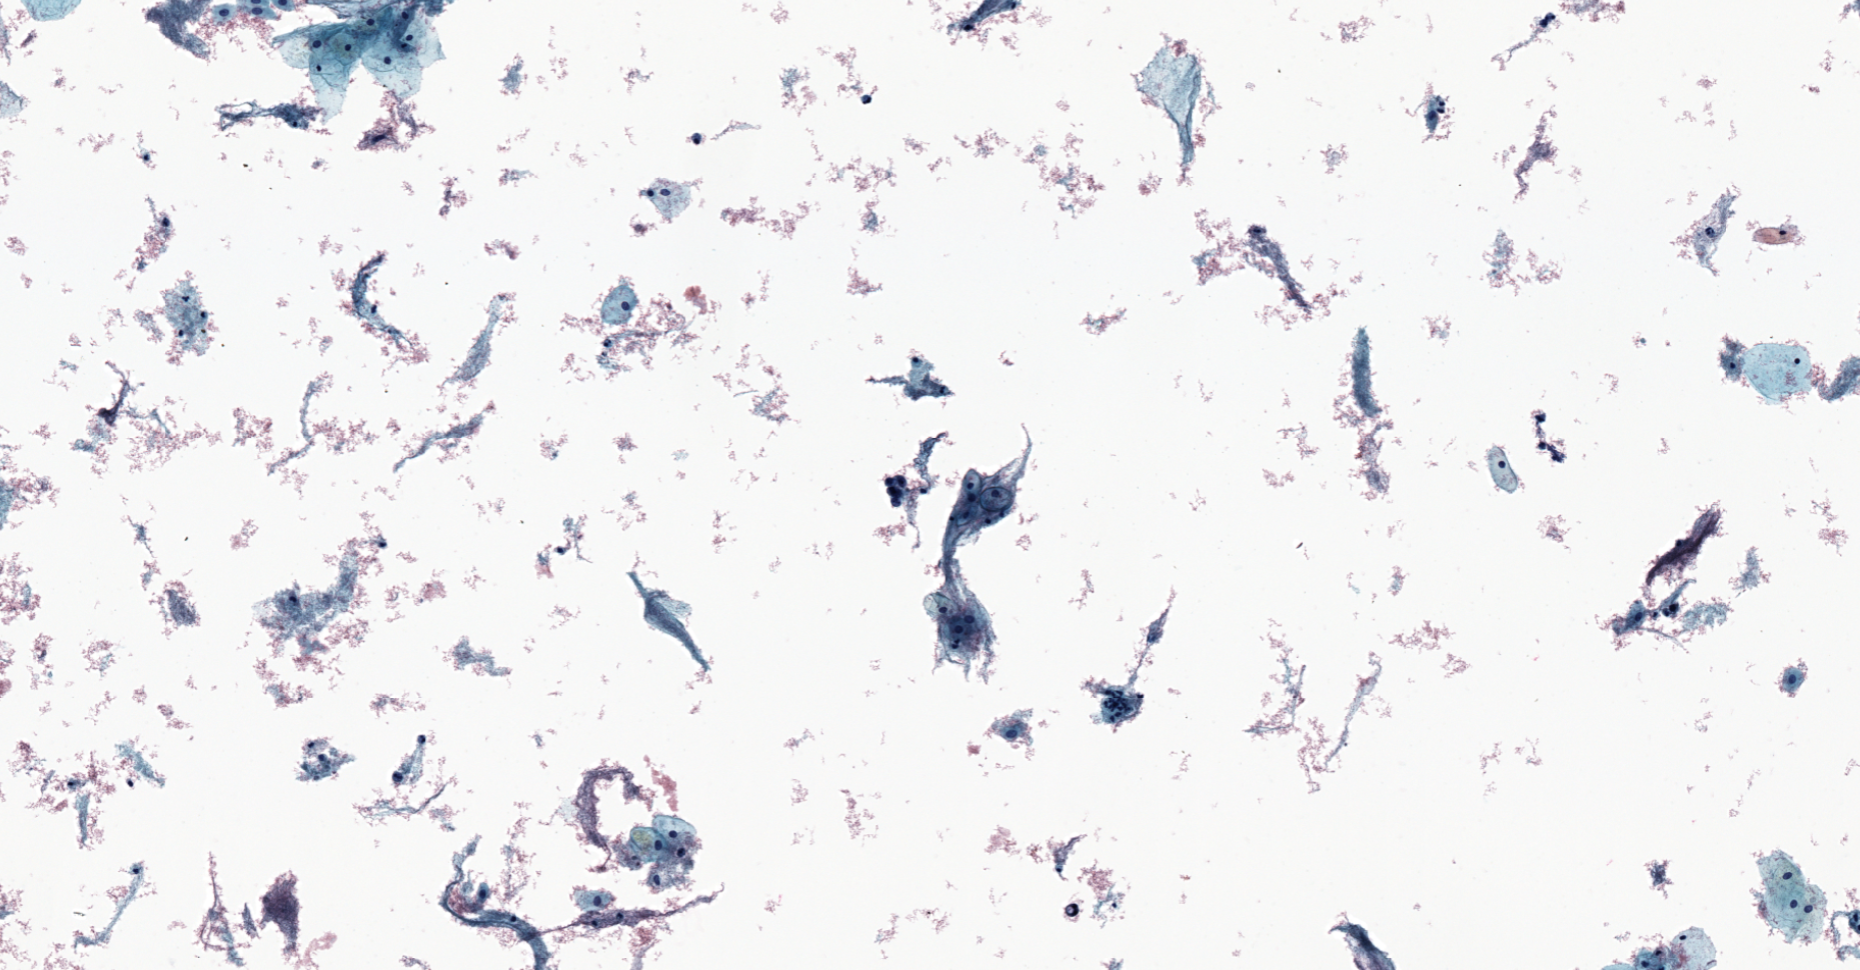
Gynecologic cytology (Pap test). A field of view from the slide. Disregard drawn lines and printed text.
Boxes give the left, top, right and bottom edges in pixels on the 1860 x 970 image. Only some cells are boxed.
- left=196, top=0, right=337, bottom=56: squamous metaplasia
- left=962, top=705, right=1034, bottom=759: squamous metaplasia